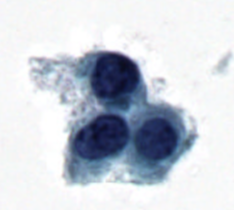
Cervical Pap test under the microscope.
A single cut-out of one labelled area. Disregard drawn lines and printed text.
HSIL.